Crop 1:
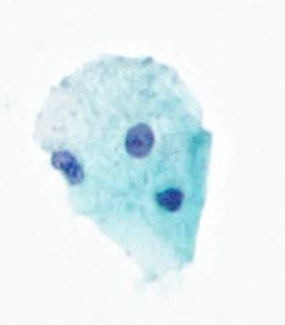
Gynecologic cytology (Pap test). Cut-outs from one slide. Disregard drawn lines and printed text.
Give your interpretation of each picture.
This shows intermediate squamous cell(s).
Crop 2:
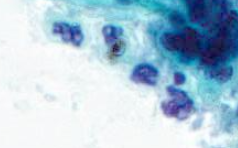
Read as neutrophil(s).
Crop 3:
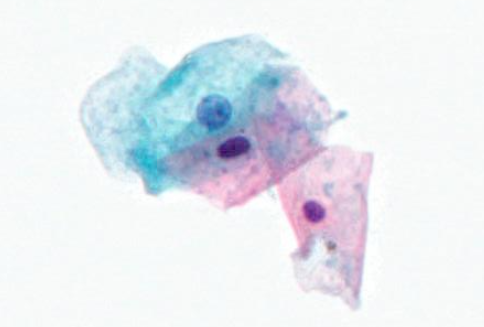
Seen here: intermediate squamous cell(s) (category: normal cellular component).
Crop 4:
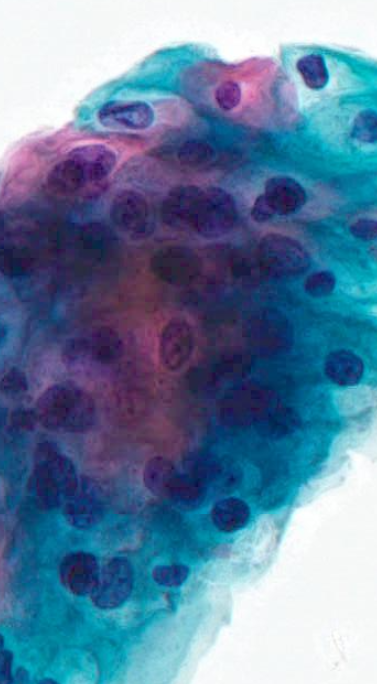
Low-grade squamous intraepithelial lesion (LSIL).
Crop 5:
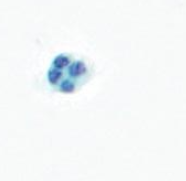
Neutrophil(s).